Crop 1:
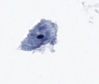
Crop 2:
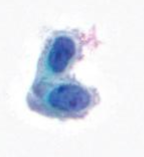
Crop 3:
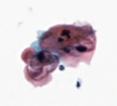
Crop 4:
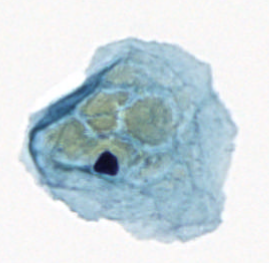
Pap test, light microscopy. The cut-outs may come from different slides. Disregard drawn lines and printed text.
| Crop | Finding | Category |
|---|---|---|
| 1 | Gardnerella vaginalis (shift in flora suggestive of bacterial vaginosis) | organism |
| 2 | high-grade squamous intraepithelial lesion (HSIL) | epithelial cell abnormality, squamous |
| 3 | low-grade squamous intraepithelial lesion (LSIL) | epithelial cell abnormality, squamous |
| 4 | intermediate squamous cell(s) | normal cellular component |